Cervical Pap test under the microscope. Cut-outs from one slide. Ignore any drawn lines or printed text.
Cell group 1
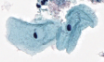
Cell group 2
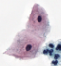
Cell group 1: superficial squamous cell(s)
Cell group 2: superficial squamous cell(s)